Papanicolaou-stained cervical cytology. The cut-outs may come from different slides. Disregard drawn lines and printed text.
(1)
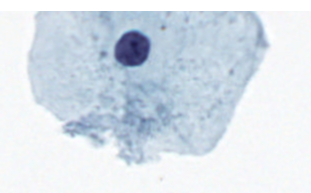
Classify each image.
Seen here: intermediate squamous cell(s) (category: normal cellular component).
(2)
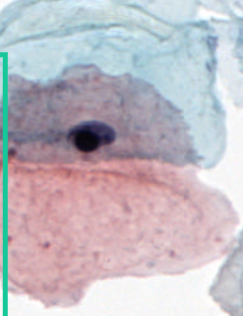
Interpretation: superficial squamous cell(s).
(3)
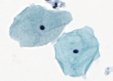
Superficial squamous cell(s). Category: normal cellular component.
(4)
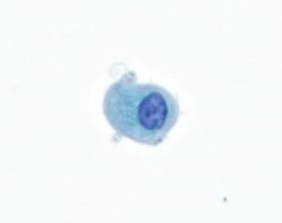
Squamous metaplasia. Category: non-neoplastic finding.
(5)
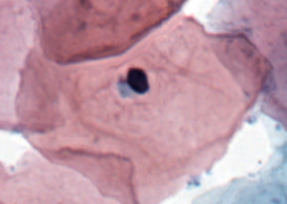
Seen here: superficial squamous cell(s) (category: normal cellular component).
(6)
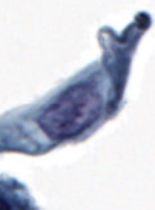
Atypical squamous cells of undetermined significance (ASC-US). Category: epithelial cell abnormality, squamous.